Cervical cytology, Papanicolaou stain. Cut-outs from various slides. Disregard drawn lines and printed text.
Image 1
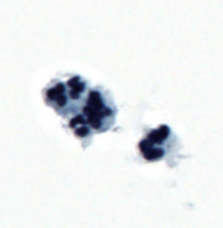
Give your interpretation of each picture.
Polymorphonuclear neutrophil(s).
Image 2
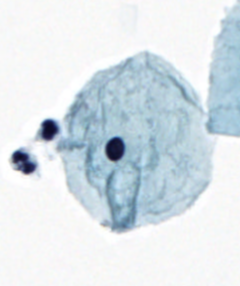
Read as superficial squamous cell(s).
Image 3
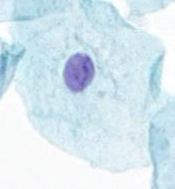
Interpretation: intermediate squamous cell(s).